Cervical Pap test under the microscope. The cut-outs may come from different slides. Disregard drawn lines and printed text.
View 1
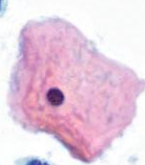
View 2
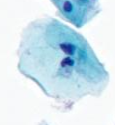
View 1: superficial squamous cell(s)
View 2: intermediate squamous cell(s)